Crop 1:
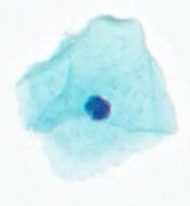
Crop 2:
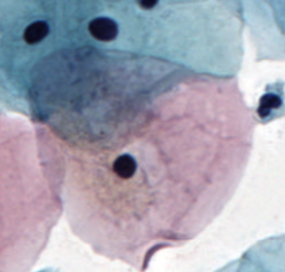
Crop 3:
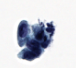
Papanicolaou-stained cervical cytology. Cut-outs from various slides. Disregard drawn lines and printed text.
Crop 1: superficial squamous cell(s)
Crop 2: superficial squamous cell(s)
Crop 3: high-grade squamous intraepithelial lesion (HSIL)